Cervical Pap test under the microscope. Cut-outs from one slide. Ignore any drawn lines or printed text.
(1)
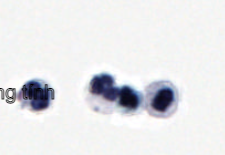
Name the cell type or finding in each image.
Interpretation: neutrophil(s).
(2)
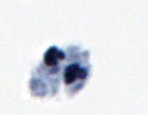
Interpretation: neutrophil(s).